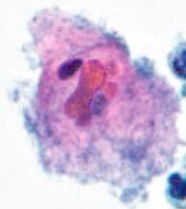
Cervical cytology, Papanicolaou stain.
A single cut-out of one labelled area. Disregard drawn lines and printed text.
Gardnerella vaginalis (shift in flora suggestive of bacterial vaginosis).